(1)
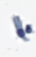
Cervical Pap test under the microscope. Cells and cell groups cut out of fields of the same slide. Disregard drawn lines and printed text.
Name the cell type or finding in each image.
Endocervical cell(s).
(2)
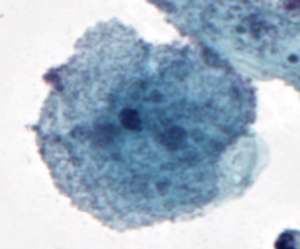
This shows shift in flora suggestive of bacterial vaginosis.
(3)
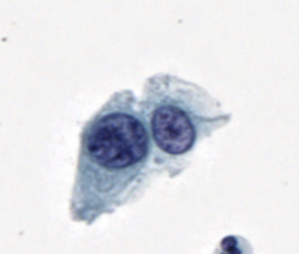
ASC-H. Category: epithelial cell abnormality, squamous.
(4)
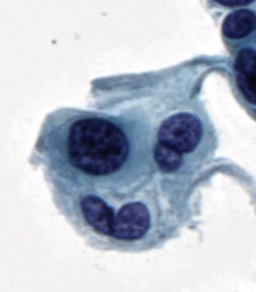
This shows high-grade squamous intraepithelial lesion (HSIL).
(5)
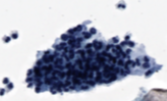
Endocervical cell(s). Category: normal cellular component.
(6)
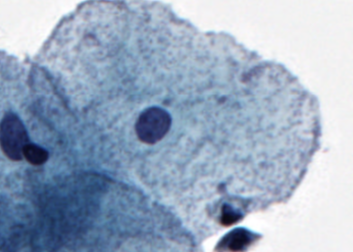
Shift in flora suggestive of bacterial vaginosis. Category: organism.